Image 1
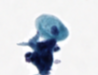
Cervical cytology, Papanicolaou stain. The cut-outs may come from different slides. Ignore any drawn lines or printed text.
This shows squamous metaplasia.
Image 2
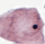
Superficial squamous cell(s).
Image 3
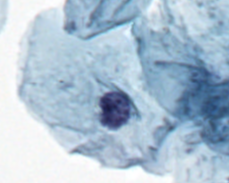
This shows intermediate squamous cell(s).
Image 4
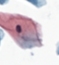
Read as superficial squamous cell(s).
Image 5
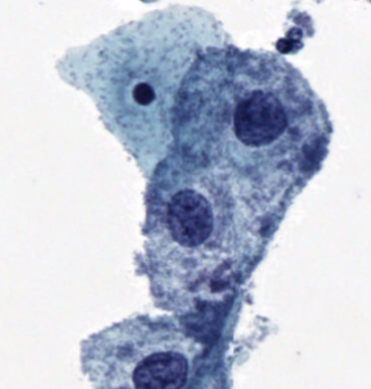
This shows low-grade squamous intraepithelial lesion (LSIL).
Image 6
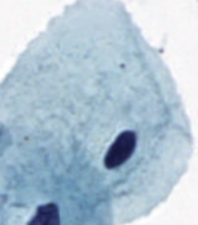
Superficial squamous cell(s).
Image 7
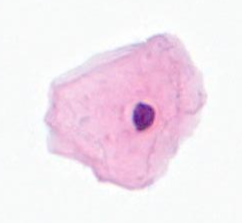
This shows superficial squamous cell(s).
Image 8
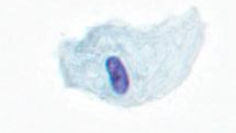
Intermediate squamous cell(s). Category: normal cellular component.